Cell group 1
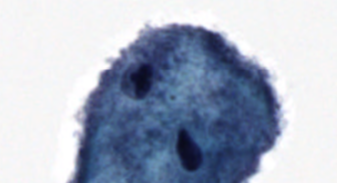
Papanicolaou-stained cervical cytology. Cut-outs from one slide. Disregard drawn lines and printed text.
Read as Gardnerella vaginalis.
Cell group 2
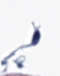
The finding here is endocervical cell(s).